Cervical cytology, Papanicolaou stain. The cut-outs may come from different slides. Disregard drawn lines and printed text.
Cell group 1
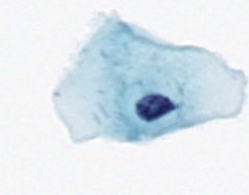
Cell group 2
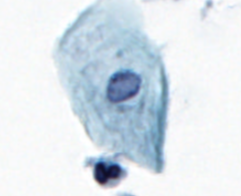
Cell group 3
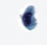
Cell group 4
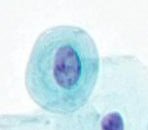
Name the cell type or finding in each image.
Cell group 1: intermediate squamous cell(s)
Cell group 2: intermediate squamous cell(s)
Cell group 3: atypical squamous cells, cannot exclude HSIL (ASC-H)
Cell group 4: squamous metaplasia